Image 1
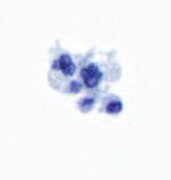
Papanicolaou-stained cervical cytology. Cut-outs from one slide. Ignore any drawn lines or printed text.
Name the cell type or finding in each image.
Interpretation: polymorphonuclear neutrophil(s).
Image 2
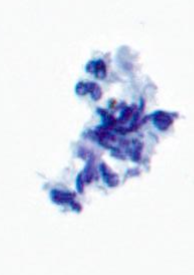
Polymorphonuclear neutrophil(s).